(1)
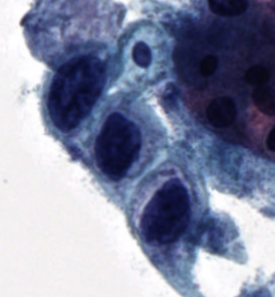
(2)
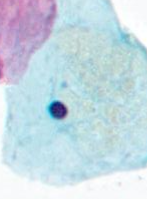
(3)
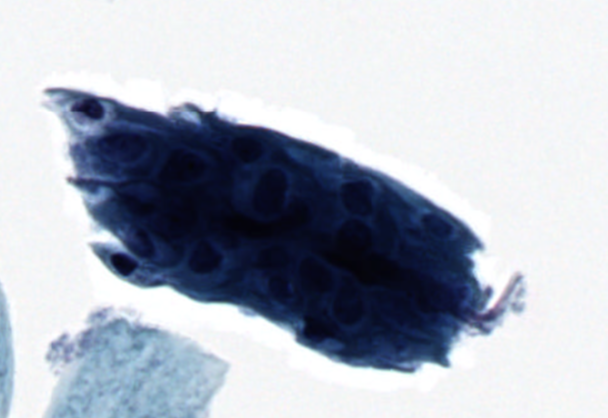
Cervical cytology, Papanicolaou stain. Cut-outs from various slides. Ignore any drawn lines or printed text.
{"image_1": "ASC-H", "image_2": "superficial squamous cell(s)", "image_3": "endocervical cell(s)"}